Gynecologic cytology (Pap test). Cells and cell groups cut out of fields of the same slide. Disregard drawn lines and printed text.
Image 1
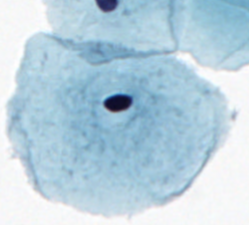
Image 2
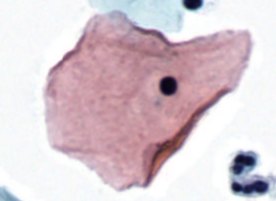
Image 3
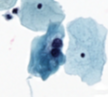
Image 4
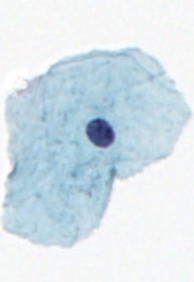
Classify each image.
Image 1: superficial squamous cell(s)
Image 2: superficial squamous cell(s)
Image 3: low-grade squamous intraepithelial lesion (LSIL)
Image 4: intermediate squamous cell(s)